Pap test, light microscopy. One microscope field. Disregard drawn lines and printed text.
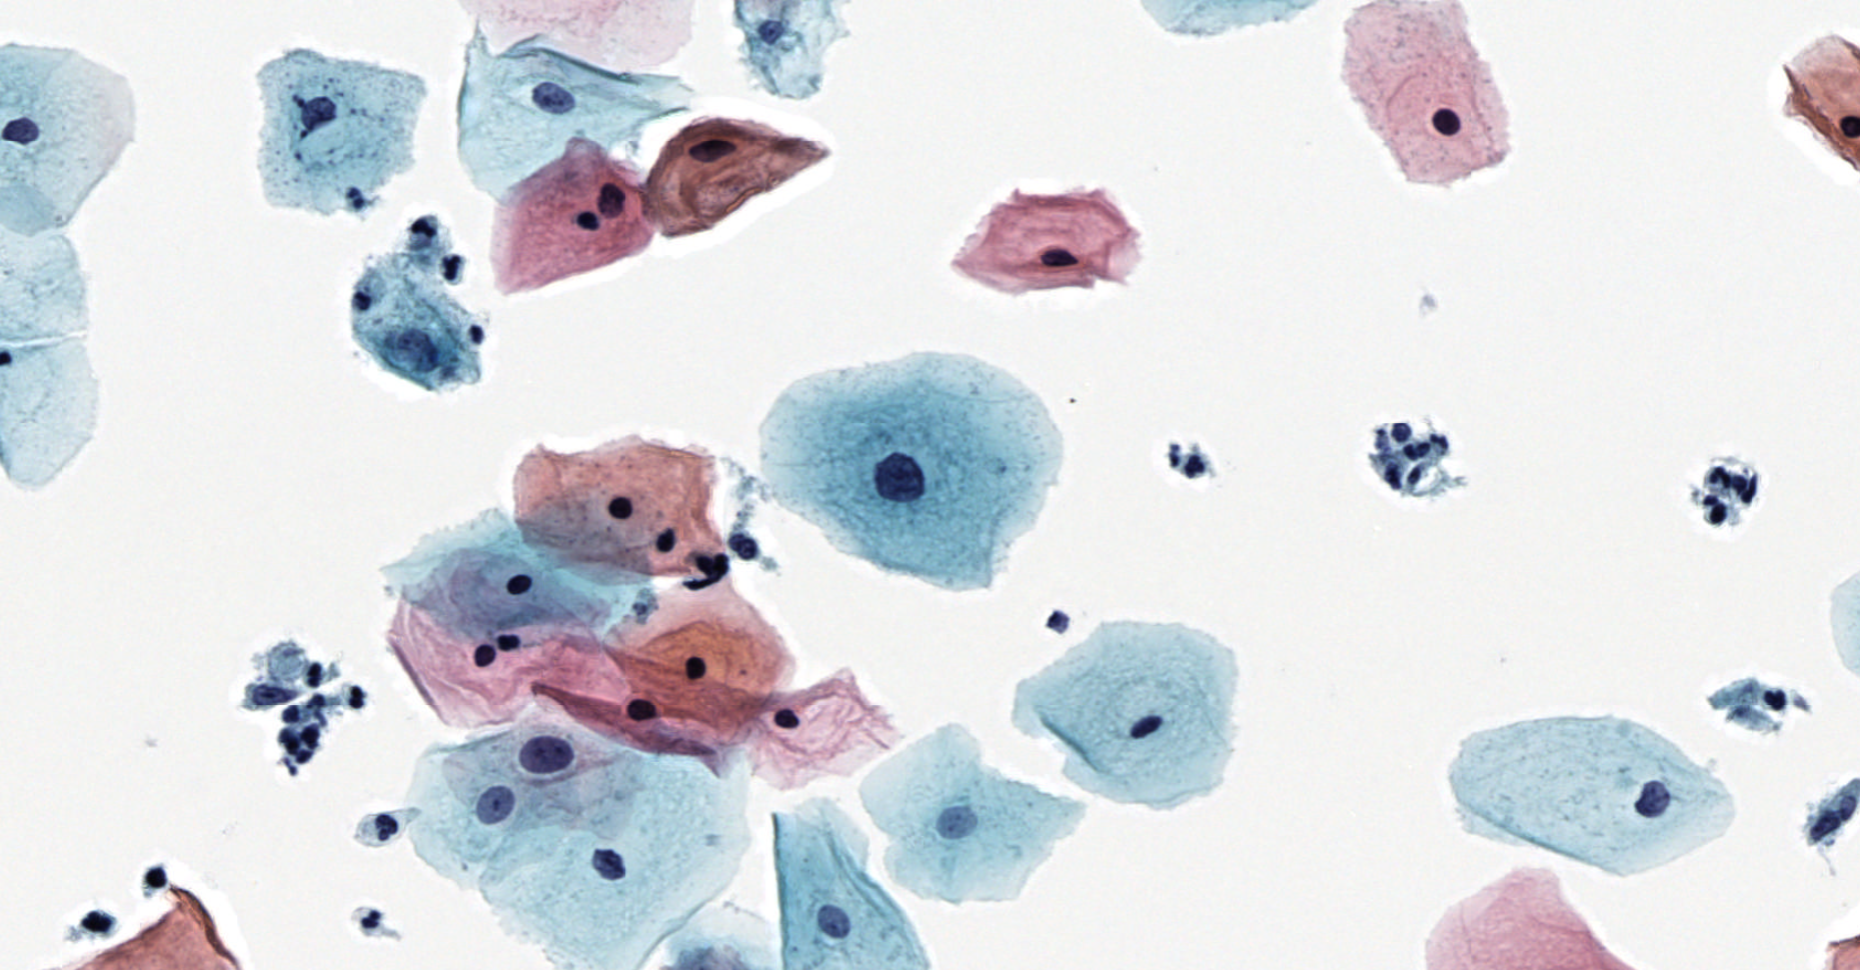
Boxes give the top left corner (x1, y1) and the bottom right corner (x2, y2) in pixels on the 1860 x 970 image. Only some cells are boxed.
1. Polymorphonuclear neutrophil(s): x1=217, y1=654, x2=382, y2=798
2. Intermediate squamous cell(s): x1=441, y1=27, x2=690, y2=212
3. Superficial squamous cell(s): x1=482, y1=396, x2=728, y2=617
4. Intermediate squamous cell(s): x1=751, y1=325, x2=1111, y2=606
5. Intermediate squamous cell(s): x1=832, y1=715, x2=1077, y2=948
6. Superficial squamous cell(s): x1=918, y1=126, x2=1176, y2=316
7. Polymorphonuclear neutrophil(s): x1=1145, y1=387, x2=1290, y2=556
8. Superficial squamous cell(s): x1=1314, y1=20, x2=1620, y2=235
9. Polymorphonuclear neutrophil(s): x1=1355, y1=405, x2=1491, y2=536
10. Intermediate squamous cell(s): x1=1432, y1=678, x2=1753, y2=887
11. Polymorphonuclear neutrophil(s): x1=1663, y1=414, x2=1787, y2=565